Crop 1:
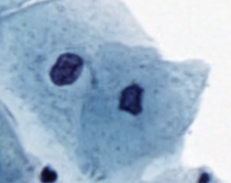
Gynecologic cytology (Pap test).
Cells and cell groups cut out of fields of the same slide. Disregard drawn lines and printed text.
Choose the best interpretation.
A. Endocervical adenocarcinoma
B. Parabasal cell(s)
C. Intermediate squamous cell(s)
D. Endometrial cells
C. Intermediate squamous cell(s)
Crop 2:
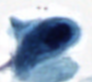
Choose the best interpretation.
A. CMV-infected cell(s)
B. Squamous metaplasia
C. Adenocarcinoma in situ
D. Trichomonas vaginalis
B. Squamous metaplasia